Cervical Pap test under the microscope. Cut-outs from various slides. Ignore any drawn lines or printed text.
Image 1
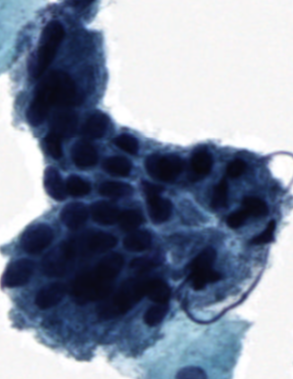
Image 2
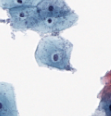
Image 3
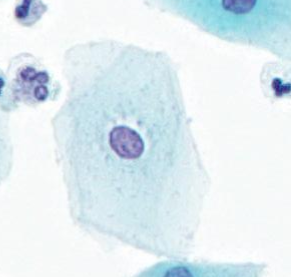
Image 1: endocervical cell(s)
Image 2: squamous cell(s) with a perinuclear halo
Image 3: squamous cell(s) with a perinuclear halo